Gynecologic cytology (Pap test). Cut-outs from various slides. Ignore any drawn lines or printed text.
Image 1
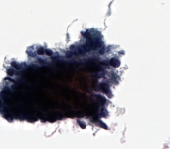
HSIL. Category: epithelial cell abnormality, squamous.
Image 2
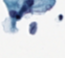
Seen here: Trichomonas vaginalis (category: organism).
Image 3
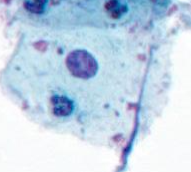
Read as intermediate squamous cell(s).